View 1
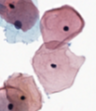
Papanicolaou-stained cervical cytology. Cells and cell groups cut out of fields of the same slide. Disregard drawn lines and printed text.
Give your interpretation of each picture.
Seen here: superficial squamous cell(s) (category: normal cellular component).
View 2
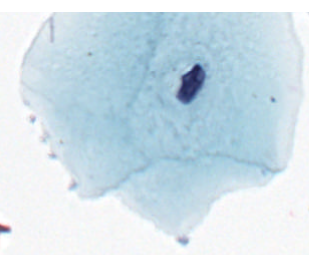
Read as intermediate squamous cell(s).
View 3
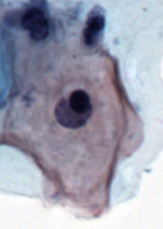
Superficial squamous cell(s). Category: normal cellular component.
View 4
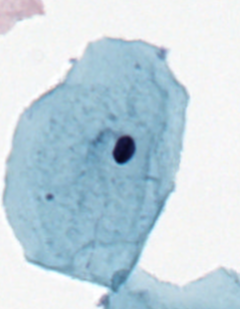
This shows superficial squamous cell(s).
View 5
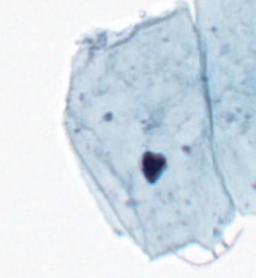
Interpretation: superficial squamous cell(s).